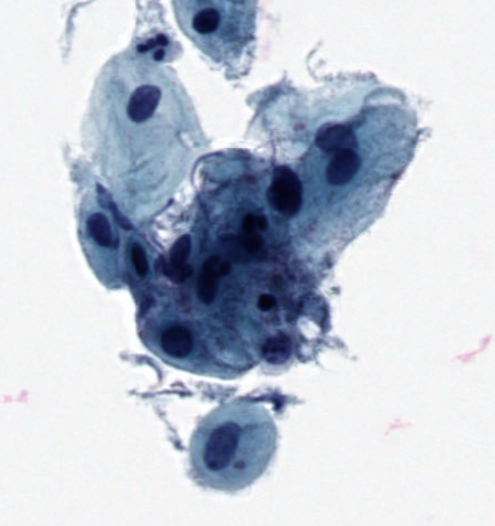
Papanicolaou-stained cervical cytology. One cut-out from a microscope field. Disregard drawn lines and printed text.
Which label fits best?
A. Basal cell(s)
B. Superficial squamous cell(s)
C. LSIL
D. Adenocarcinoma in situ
C. LSIL